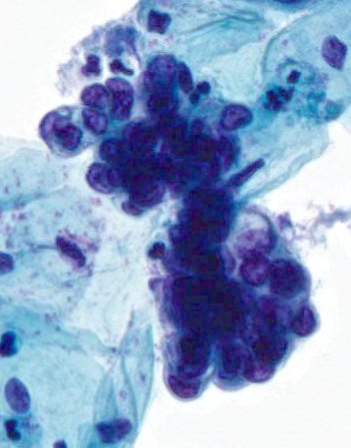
Gynecologic cytology (Pap test).
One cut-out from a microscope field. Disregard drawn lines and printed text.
Finding: HSIL
Category: epithelial cell abnormality, squamous